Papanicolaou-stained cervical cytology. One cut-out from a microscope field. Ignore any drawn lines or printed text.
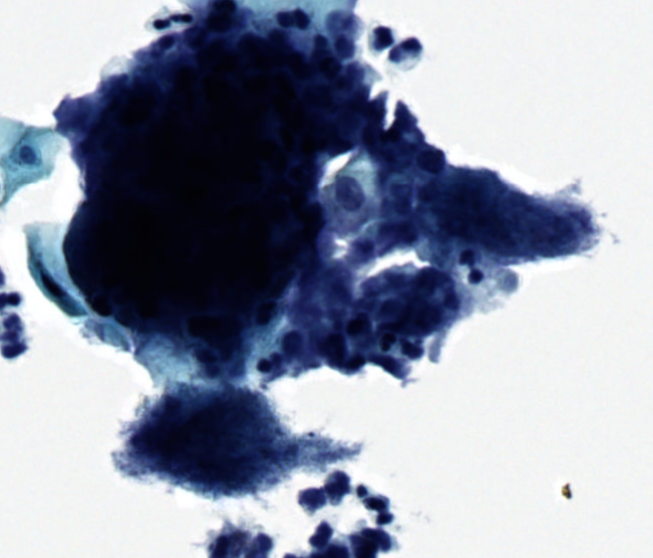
Finding: bacteria morphologically consistent with Actinomyces spp.
Category: organism